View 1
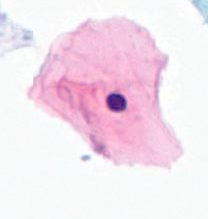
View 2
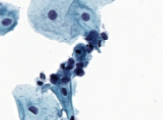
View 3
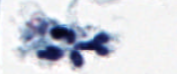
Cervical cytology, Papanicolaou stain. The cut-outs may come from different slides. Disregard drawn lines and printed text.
View 1: superficial squamous cell(s)
View 2: neutrophil(s)
View 3: neutrophil(s)